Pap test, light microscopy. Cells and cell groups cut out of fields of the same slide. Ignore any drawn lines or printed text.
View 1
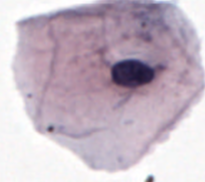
Finding: superficial squamous cell(s)
Category: normal cellular component
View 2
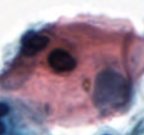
Finding: superficial squamous cell(s)
Category: normal cellular component
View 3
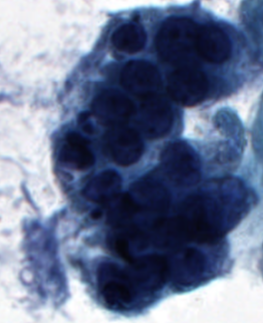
Finding: endocervical glandular cell(s)
Category: normal cellular component
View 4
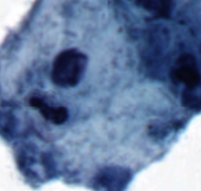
Finding: superficial squamous cell(s)
Category: normal cellular component
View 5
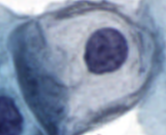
Finding: ASC-US
Category: epithelial cell abnormality, squamous
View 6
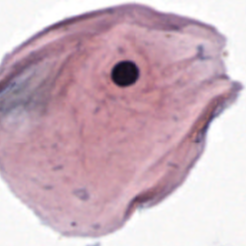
Finding: superficial squamous cell(s)
Category: normal cellular component
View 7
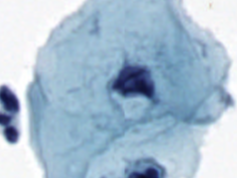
Finding: superficial squamous cell(s)
Category: normal cellular component
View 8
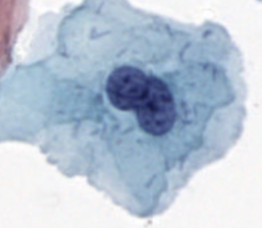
Finding: squamous cell(s) with repair
Category: non-neoplastic finding